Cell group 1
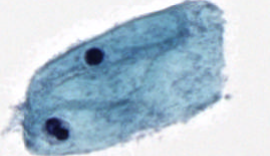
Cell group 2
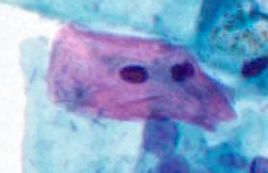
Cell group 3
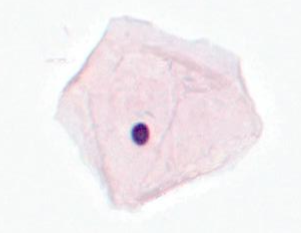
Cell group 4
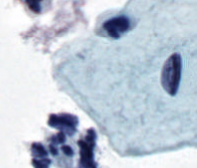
Cervical Pap test under the microscope.
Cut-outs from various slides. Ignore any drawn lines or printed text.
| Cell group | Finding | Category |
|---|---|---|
| 1 | superficial squamous cell(s) | normal cellular component |
| 2 | superficial squamous cell(s) | normal cellular component |
| 3 | superficial squamous cell(s) | normal cellular component |
| 4 | intermediate squamous cell(s) | normal cellular component |